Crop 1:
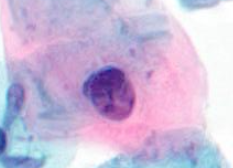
Papanicolaou-stained cervical cytology.
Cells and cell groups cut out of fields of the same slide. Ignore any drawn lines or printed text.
Finding: low-grade squamous intraepithelial lesion (LSIL)
Category: epithelial cell abnormality, squamous
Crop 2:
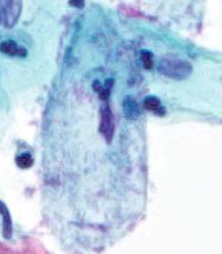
Finding: Gardnerella vaginalis (shift in flora suggestive of bacterial vaginosis)
Category: organism
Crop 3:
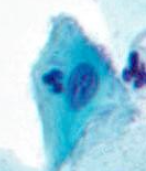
Finding: squamous metaplasia
Category: non-neoplastic finding